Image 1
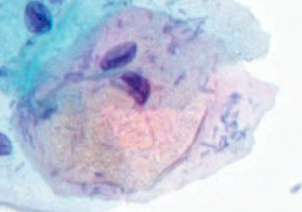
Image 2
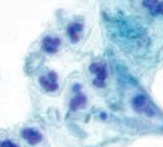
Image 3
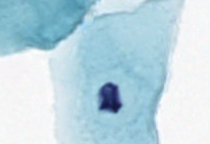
Cervical cytology, Papanicolaou stain.
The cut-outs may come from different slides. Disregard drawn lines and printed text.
Image 1: superficial squamous cell(s)
Image 2: polymorphonuclear neutrophil(s)
Image 3: superficial squamous cell(s)